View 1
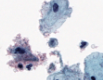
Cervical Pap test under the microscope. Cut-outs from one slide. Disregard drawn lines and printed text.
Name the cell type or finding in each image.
Read as Trichomonas vaginalis.
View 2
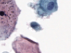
Trichomonas vaginalis. Category: organism.
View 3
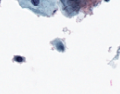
Read as Trichomonas vaginalis.
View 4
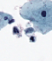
Seen here: Trichomonas vaginalis (category: organism).
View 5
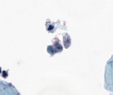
Read as Trichomonas vaginalis.
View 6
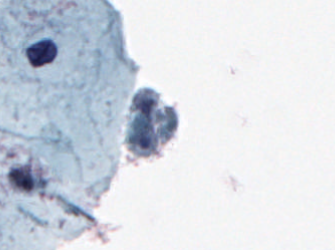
Interpretation: Trichomonas vaginalis.
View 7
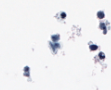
The finding here is Trichomonas vaginalis.
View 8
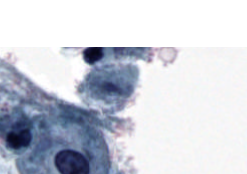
This shows Trichomonas vaginalis.